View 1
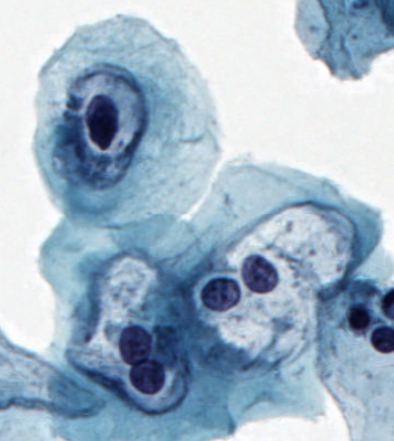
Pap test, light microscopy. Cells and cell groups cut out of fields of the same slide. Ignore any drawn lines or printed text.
Seen here: low-grade squamous intraepithelial lesion (LSIL) (category: epithelial cell abnormality, squamous).
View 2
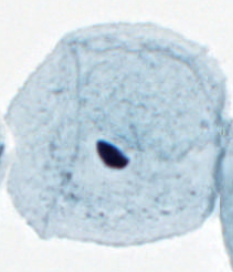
Read as intermediate squamous cell(s).
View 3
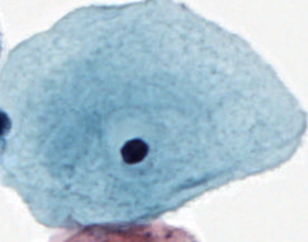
Intermediate squamous cell(s). Category: normal cellular component.
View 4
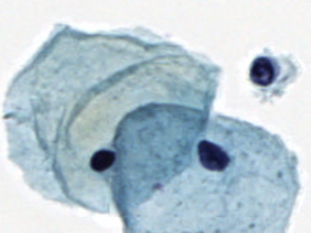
Interpretation: intermediate squamous cell(s).
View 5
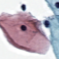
Interpretation: superficial squamous cell(s).
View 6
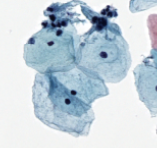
The finding here is intermediate squamous cell(s).